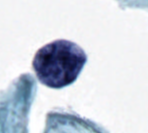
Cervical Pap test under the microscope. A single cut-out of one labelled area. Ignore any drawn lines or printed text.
Atypical squamous cells, cannot exclude HSIL (ASC-H).